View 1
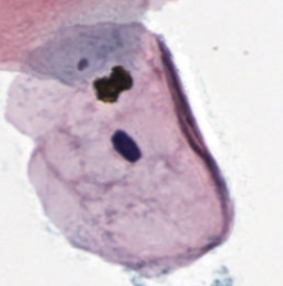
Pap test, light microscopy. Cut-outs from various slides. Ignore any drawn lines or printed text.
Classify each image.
Seen here: superficial squamous cell(s) (category: normal cellular component).
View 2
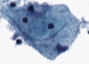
Read as shift in flora suggestive of bacterial vaginosis.